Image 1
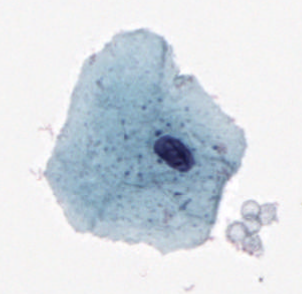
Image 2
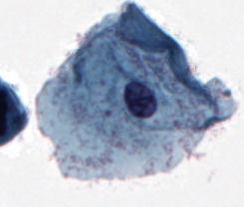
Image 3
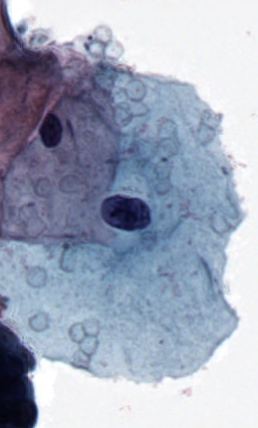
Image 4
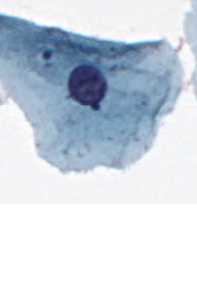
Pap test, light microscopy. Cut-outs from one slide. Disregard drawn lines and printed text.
Image 1: intermediate squamous cell(s)
Image 2: intermediate squamous cell(s)
Image 3: intermediate squamous cell(s)
Image 4: intermediate squamous cell(s)